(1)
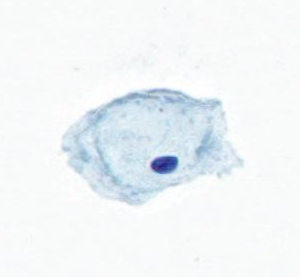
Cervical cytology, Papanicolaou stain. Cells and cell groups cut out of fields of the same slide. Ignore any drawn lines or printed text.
Superficial squamous cell(s). Category: normal cellular component.
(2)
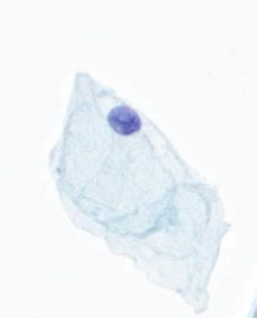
Intermediate squamous cell(s).
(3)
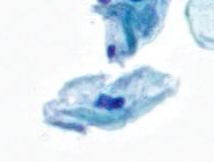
ASC-US. Category: epithelial cell abnormality, squamous.
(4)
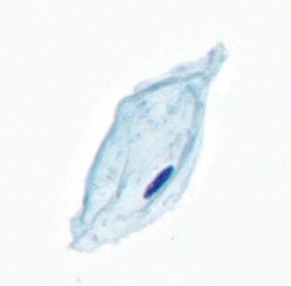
Read as superficial squamous cell(s).